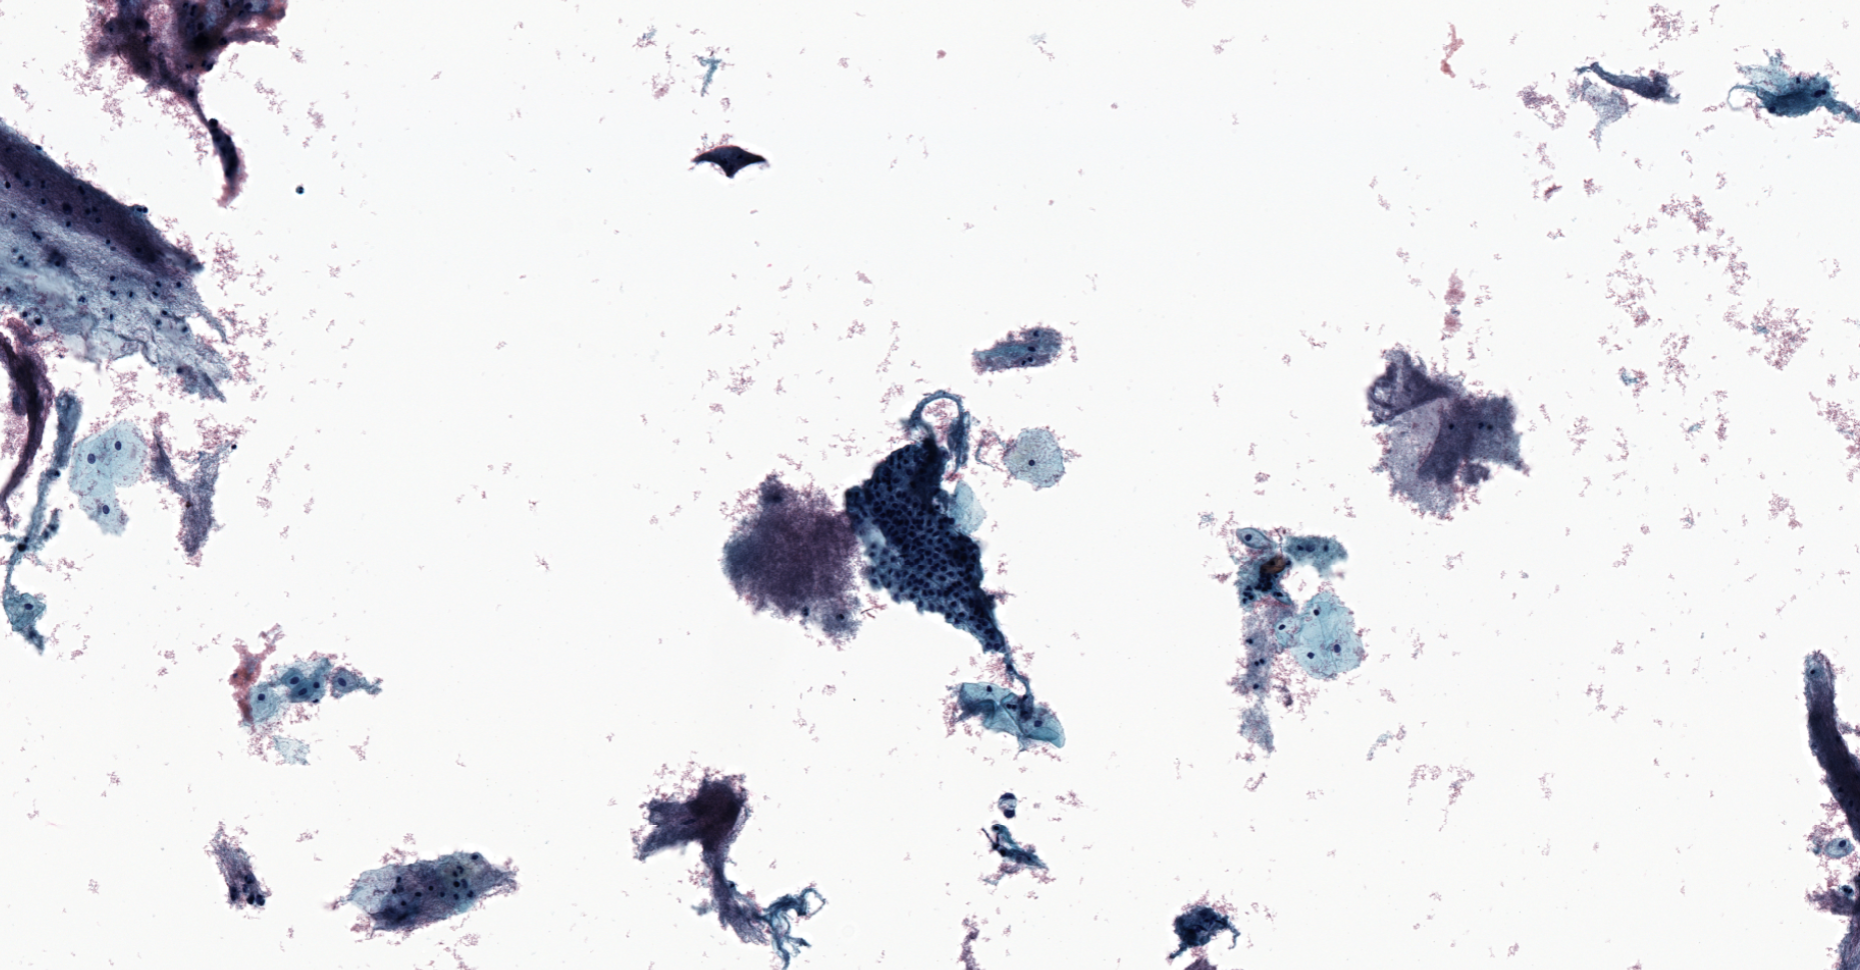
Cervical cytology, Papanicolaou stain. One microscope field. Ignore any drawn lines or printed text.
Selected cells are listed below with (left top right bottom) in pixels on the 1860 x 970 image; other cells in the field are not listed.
- (275 647 391 731): squamous metaplasia
- (817 396 1062 702): endocervical cell(s)